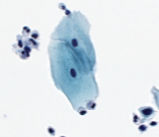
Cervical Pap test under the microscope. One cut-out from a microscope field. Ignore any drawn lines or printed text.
Interpretation: superficial squamous cell(s).